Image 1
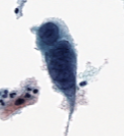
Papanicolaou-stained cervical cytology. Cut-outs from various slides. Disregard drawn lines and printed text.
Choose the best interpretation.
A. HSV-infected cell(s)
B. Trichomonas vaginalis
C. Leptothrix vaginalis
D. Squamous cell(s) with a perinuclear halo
A. HSV-infected cell(s)
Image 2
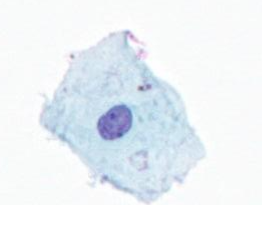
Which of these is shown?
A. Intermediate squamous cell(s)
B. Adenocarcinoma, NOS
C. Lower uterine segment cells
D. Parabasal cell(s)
A. Intermediate squamous cell(s)
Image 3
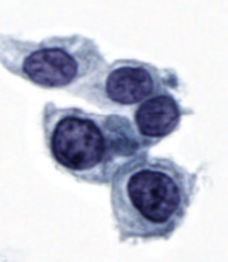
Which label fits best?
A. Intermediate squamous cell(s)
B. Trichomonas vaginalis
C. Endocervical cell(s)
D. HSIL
D. HSIL